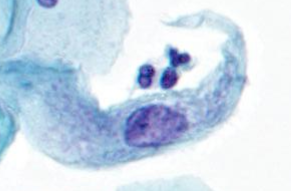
Gynecologic cytology (Pap test).
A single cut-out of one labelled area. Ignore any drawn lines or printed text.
Seen here: ASC-US (category: epithelial cell abnormality, squamous).